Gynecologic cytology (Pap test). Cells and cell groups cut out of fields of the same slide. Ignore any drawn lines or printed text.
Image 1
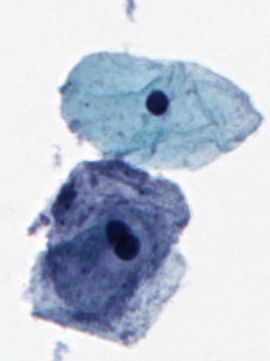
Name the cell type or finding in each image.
Seen here: Gardnerella vaginalis (shift in flora suggestive of bacterial vaginosis) (category: organism).
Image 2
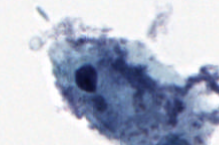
Interpretation: Gardnerella vaginalis (shift in flora suggestive of bacterial vaginosis).
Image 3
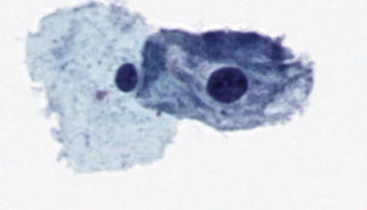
Read as Gardnerella vaginalis (shift in flora suggestive of bacterial vaginosis).
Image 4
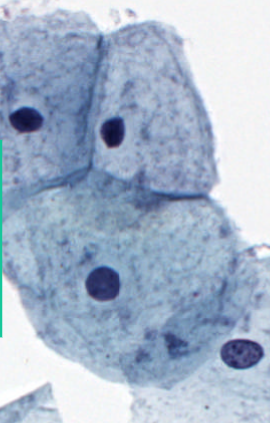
Interpretation: intermediate squamous cell(s).
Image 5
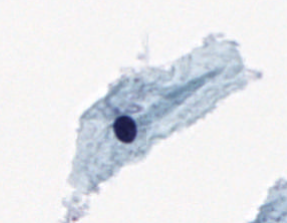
Intermediate squamous cell(s).